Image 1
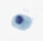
Cervical Pap test under the microscope.
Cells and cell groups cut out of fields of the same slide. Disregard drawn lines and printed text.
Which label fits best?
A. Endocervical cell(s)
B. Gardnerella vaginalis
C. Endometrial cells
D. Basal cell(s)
D. Basal cell(s)
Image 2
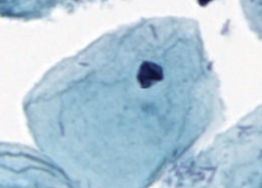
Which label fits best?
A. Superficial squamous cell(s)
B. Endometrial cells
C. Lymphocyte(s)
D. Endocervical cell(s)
A. Superficial squamous cell(s)
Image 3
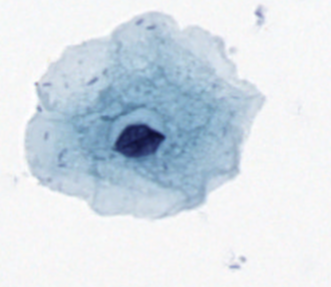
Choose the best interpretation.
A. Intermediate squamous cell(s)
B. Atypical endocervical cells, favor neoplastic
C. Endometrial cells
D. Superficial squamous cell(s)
A. Intermediate squamous cell(s)